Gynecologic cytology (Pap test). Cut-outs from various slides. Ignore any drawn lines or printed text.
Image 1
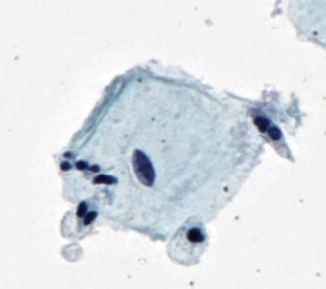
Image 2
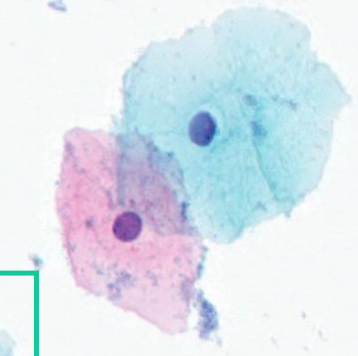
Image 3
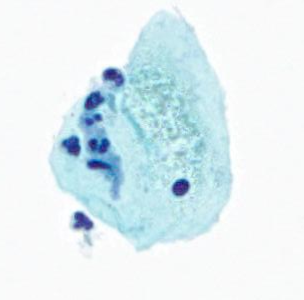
Image 1: intermediate squamous cell(s)
Image 2: superficial squamous cell(s)
Image 3: superficial squamous cell(s)